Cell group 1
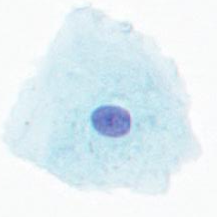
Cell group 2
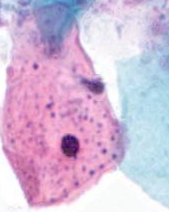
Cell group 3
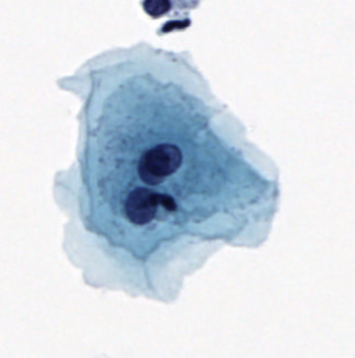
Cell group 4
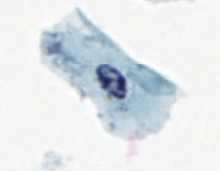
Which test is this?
Papanicolaou-stained cervical cytology.
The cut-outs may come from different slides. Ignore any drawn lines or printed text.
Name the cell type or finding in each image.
Cell group 1: intermediate squamous cell(s)
Cell group 2: superficial squamous cell(s)
Cell group 3: intermediate squamous cell(s)
Cell group 4: intermediate squamous cell(s)